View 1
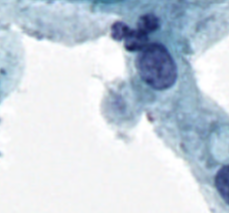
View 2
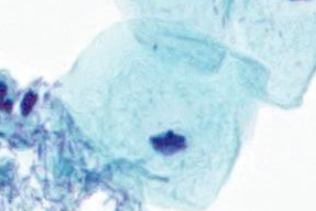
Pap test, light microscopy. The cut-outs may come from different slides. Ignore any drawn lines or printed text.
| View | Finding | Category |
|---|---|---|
| 1 | Trichomonas vaginalis | organism |
| 2 | superficial squamous cell(s) | normal cellular component |